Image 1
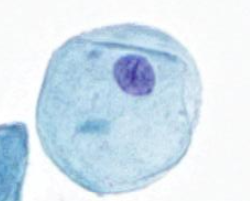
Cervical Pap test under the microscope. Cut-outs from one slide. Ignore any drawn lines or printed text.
{"finding": "intermediate squamous cell(s)", "category": "normal cellular component"}
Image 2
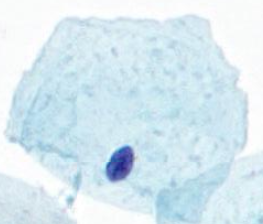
{"finding": "intermediate squamous cell(s)", "category": "normal cellular component"}
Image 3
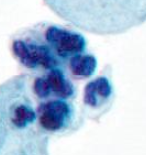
{"finding": "neutrophil(s)"}
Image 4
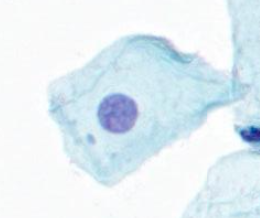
{"finding": "ASC-US", "category": "epithelial cell abnormality, squamous"}
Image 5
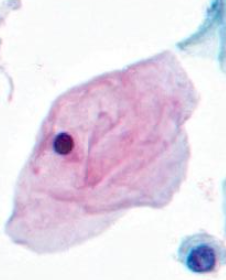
{"finding": "superficial squamous cell(s)", "category": "normal cellular component"}
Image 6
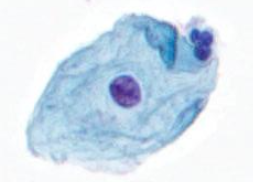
{"finding": "intermediate squamous cell(s)", "category": "normal cellular component"}
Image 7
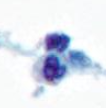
{"finding": "neutrophil(s)"}
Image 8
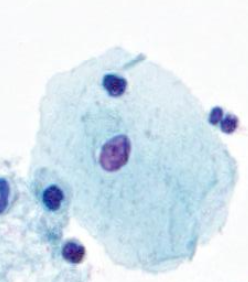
{"finding": "intermediate squamous cell(s)", "category": "normal cellular component"}